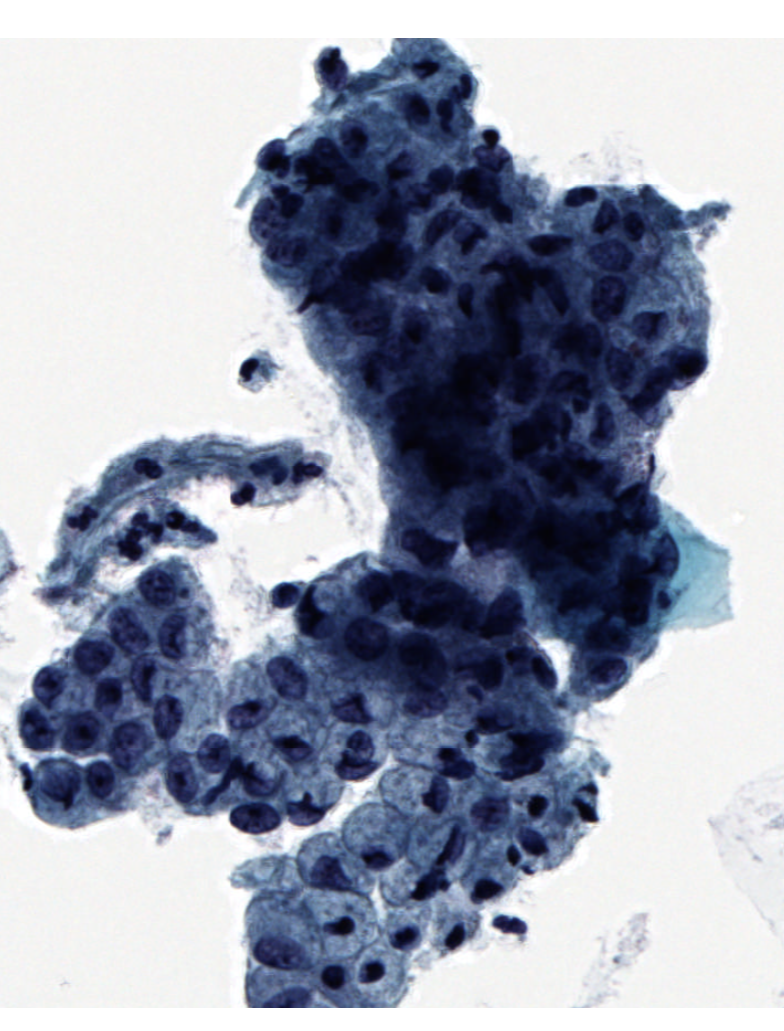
Pap test, light microscopy.
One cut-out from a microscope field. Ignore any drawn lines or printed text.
Endocervical glandular cell(s). Category: normal cellular component.